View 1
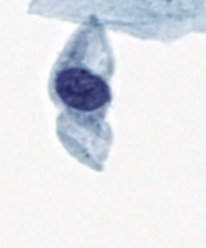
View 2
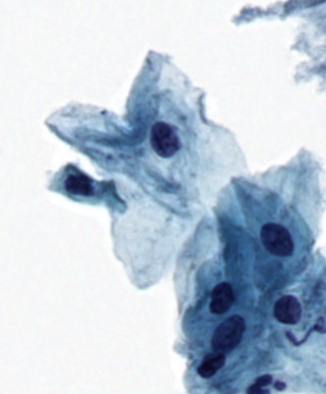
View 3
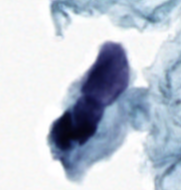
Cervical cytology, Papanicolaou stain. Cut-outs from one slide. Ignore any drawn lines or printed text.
{"view_1": "ASC-US", "view_2": "intermediate squamous cell(s)", "view_3": "ASC-H"}